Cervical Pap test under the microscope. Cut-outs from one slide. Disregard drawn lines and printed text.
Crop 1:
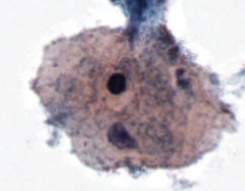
Read as superficial squamous cell(s).
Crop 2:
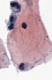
Interpretation: superficial squamous cell(s).
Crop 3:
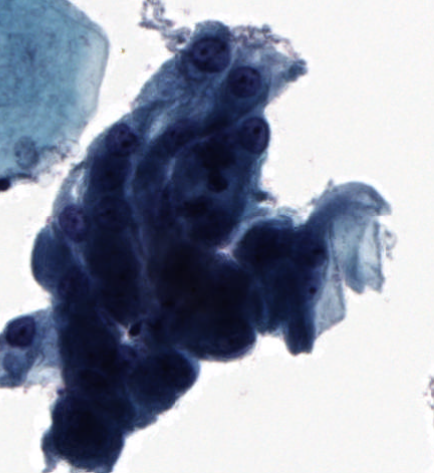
The finding here is ASC-H.
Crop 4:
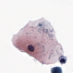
Read as superficial squamous cell(s).
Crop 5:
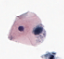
Superficial squamous cell(s). Category: normal cellular component.
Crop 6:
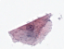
Interpretation: superficial squamous cell(s).